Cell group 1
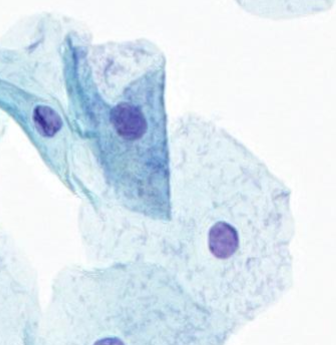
Cervical Pap test under the microscope.
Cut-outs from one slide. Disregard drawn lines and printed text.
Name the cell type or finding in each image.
This shows ASC-US.
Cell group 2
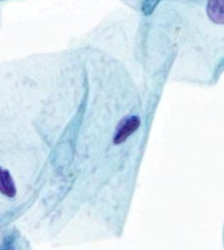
Interpretation: ASC-US.
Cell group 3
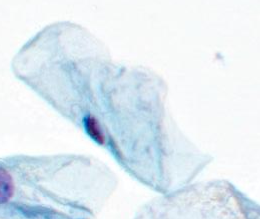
Read as superficial squamous cell(s).
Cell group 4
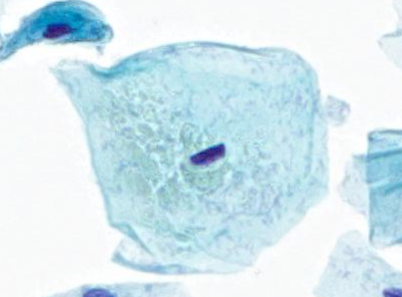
Seen here: superficial squamous cell(s) (category: normal cellular component).
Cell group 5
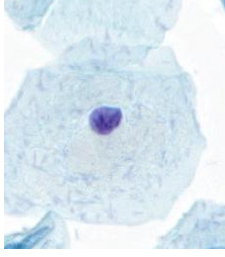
This shows ASC-US.